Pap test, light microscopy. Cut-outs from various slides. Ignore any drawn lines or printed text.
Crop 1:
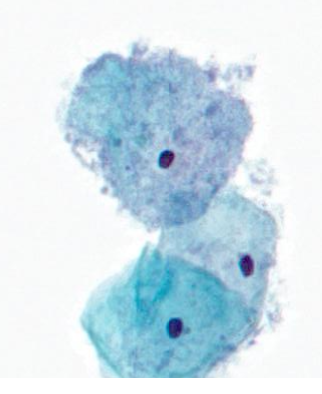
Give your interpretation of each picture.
The finding here is shift in flora suggestive of bacterial vaginosis.
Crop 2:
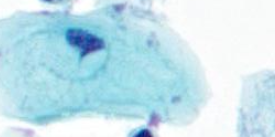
This shows superficial squamous cell(s).
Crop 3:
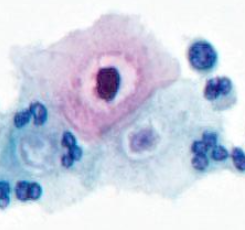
Interpretation: ASC-US.
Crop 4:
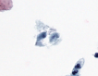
Trichomonas vaginalis.